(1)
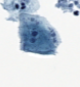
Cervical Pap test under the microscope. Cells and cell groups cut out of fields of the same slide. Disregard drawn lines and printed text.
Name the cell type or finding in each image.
Shift in flora suggestive of bacterial vaginosis.
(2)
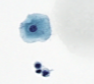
The finding here is squamous metaplasia.
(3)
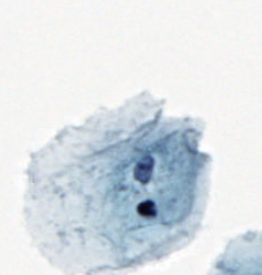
Intermediate squamous cell(s). Category: normal cellular component.
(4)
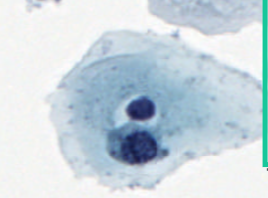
Seen here: intermediate squamous cell(s) (category: normal cellular component).
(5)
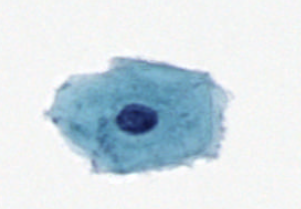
Squamous metaplasia. Category: non-neoplastic finding.
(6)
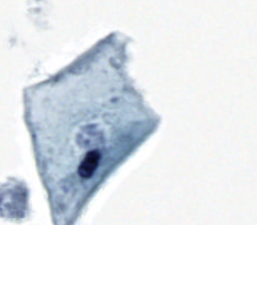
Superficial squamous cell(s). Category: normal cellular component.